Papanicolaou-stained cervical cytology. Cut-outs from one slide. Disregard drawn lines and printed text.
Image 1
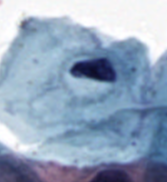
{"finding": "superficial squamous cell(s)", "category": "normal cellular component"}
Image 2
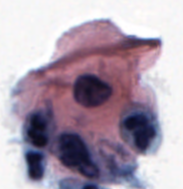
{"finding": "superficial squamous cell(s)", "category": "normal cellular component"}
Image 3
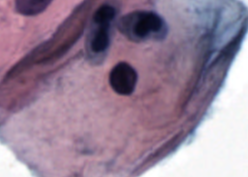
{"finding": "superficial squamous cell(s)", "category": "normal cellular component"}
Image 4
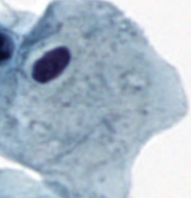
{"finding": "superficial squamous cell(s)", "category": "normal cellular component"}
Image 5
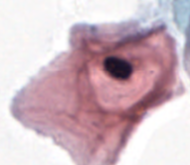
{"finding": "superficial squamous cell(s)", "category": "normal cellular component"}